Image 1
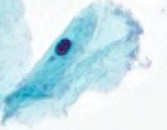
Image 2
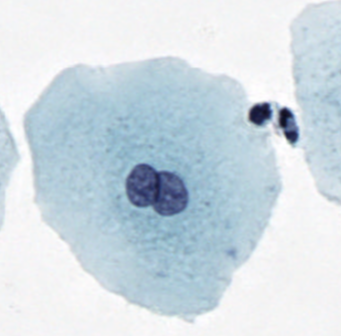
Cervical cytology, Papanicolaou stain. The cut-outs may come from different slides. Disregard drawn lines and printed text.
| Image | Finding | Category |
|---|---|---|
| 1 | superficial squamous cell(s) | normal cellular component |
| 2 | intermediate squamous cell(s) | normal cellular component |